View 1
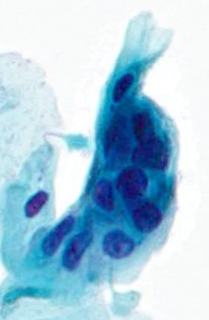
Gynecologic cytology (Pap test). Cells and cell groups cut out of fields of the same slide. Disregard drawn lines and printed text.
Finding: atypical squamous cells of undetermined significance (ASC-US)
Category: epithelial cell abnormality, squamous
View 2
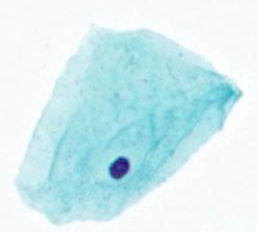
Finding: superficial squamous cell(s)
Category: normal cellular component
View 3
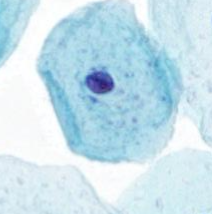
Finding: intermediate squamous cell(s)
Category: normal cellular component